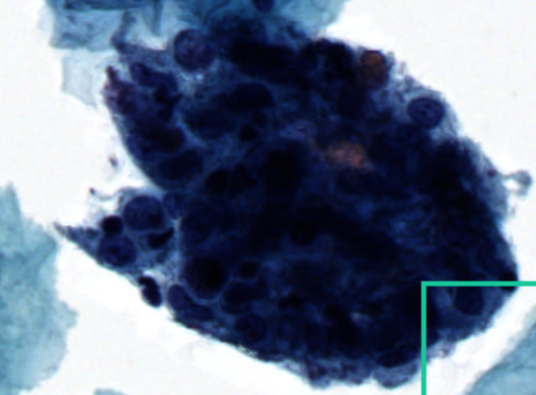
Pap test, light microscopy.
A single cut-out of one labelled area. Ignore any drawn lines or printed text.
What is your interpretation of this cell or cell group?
This shows endocervical glandular cell(s).